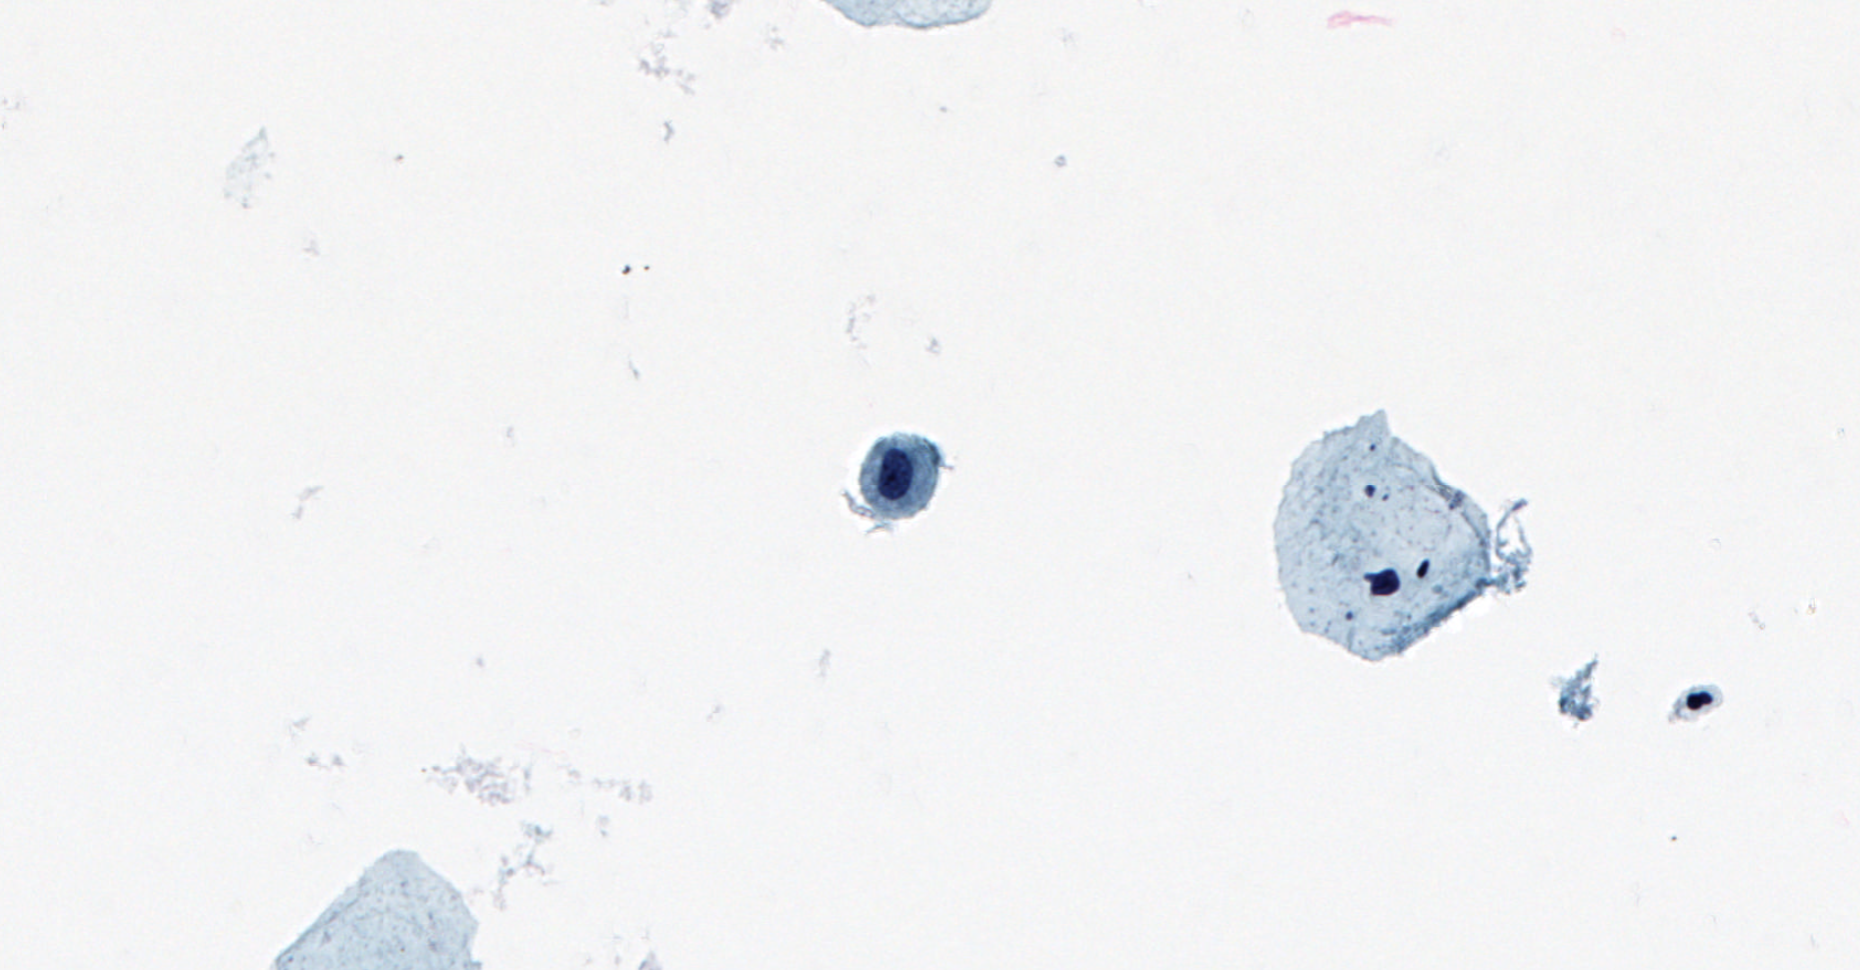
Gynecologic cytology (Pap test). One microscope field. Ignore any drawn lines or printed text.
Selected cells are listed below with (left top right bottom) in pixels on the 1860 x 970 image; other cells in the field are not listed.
- (809 403 1077 574): parabasal cell(s)
- (1241 388 1637 764): superficial squamous cell(s)
- (1661 652 1779 751): polymorphonuclear neutrophil(s)